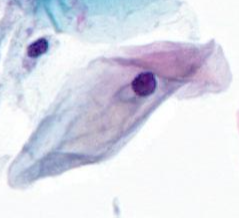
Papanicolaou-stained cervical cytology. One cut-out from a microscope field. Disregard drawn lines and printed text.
Seen here: superficial squamous cell(s) (category: normal cellular component).